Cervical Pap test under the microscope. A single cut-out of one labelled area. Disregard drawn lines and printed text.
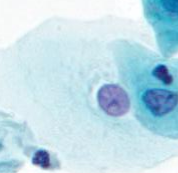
Finding: intermediate squamous cell(s)
Category: normal cellular component